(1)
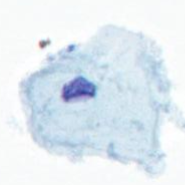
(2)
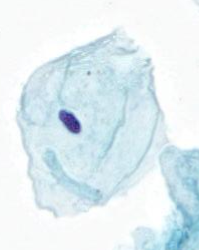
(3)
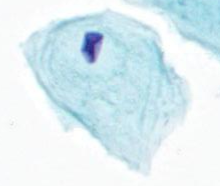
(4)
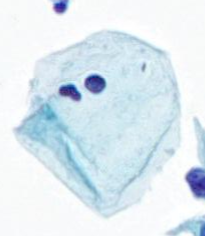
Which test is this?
Gynecologic cytology (Pap test).
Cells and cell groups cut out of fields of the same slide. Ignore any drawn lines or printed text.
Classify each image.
Image 1: intermediate squamous cell(s)
Image 2: intermediate squamous cell(s)
Image 3: intermediate squamous cell(s)
Image 4: intermediate squamous cell(s)